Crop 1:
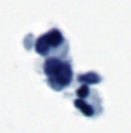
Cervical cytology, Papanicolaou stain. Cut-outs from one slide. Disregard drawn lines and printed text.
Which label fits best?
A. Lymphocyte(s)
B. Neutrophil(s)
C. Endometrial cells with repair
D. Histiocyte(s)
B. Neutrophil(s)
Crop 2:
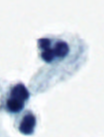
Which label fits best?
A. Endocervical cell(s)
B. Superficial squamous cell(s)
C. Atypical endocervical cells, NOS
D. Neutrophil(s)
D. Neutrophil(s)